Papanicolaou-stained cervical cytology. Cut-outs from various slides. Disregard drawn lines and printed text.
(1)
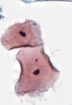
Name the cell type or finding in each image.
This shows superficial squamous cell(s).
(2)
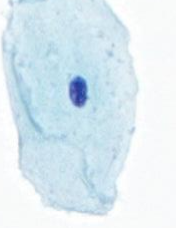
The finding here is superficial squamous cell(s).
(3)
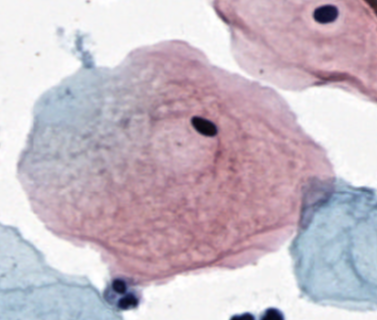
Superficial squamous cell(s).
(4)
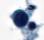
Read as ASC-H.
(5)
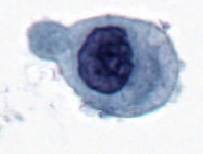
HSIL. Category: epithelial cell abnormality, squamous.
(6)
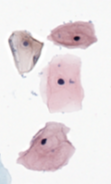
This shows superficial squamous cell(s).